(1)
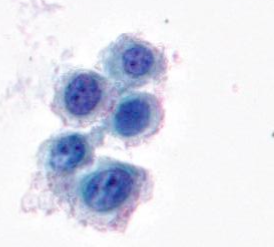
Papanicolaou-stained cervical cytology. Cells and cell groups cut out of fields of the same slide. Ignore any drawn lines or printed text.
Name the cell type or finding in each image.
Interpretation: high-grade squamous intraepithelial lesion (HSIL).
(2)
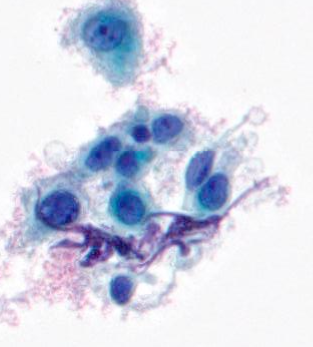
High-grade squamous intraepithelial lesion (HSIL). Category: epithelial cell abnormality, squamous.
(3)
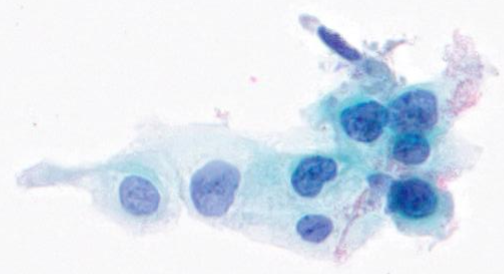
High-grade squamous intraepithelial lesion (HSIL).
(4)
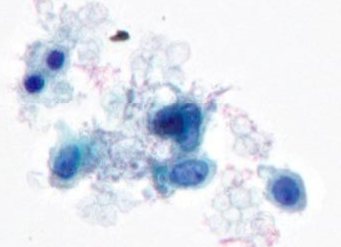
Seen here: high-grade squamous intraepithelial lesion (HSIL) (category: epithelial cell abnormality, squamous).
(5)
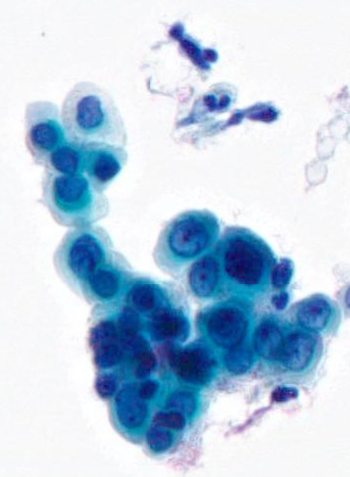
Interpretation: high-grade squamous intraepithelial lesion (HSIL).
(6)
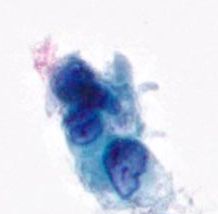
Read as high-grade squamous intraepithelial lesion (HSIL).
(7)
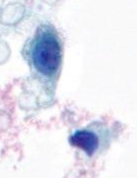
This shows atypical squamous cells, cannot exclude HSIL (ASC-H).
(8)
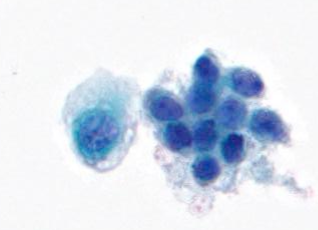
High-grade squamous intraepithelial lesion (HSIL). Category: epithelial cell abnormality, squamous.